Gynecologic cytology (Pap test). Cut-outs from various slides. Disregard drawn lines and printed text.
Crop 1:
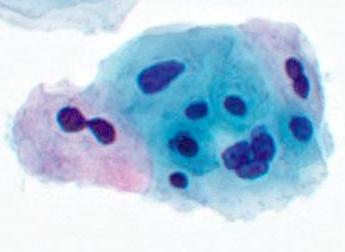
Low-grade squamous intraepithelial lesion (LSIL). Category: epithelial cell abnormality, squamous.
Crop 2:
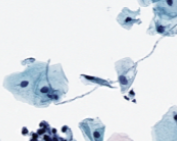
Read as Candida spp.
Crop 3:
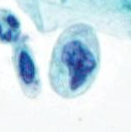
Seen here: low-grade squamous intraepithelial lesion (LSIL) (category: epithelial cell abnormality, squamous).
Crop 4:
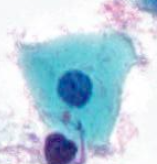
Squamous metaplasia.
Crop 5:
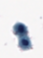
Read as basal cell(s).